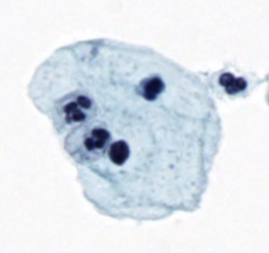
Cervical cytology, Papanicolaou stain.
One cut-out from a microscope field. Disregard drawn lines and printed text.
Seen here: superficial squamous cell(s) (category: normal cellular component).